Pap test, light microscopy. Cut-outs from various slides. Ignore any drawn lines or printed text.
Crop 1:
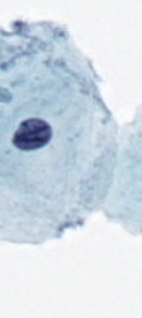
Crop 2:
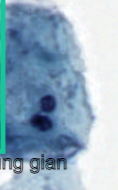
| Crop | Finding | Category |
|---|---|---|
| 1 | intermediate squamous cell(s) | normal cellular component |
| 2 | intermediate squamous cell(s) | normal cellular component |